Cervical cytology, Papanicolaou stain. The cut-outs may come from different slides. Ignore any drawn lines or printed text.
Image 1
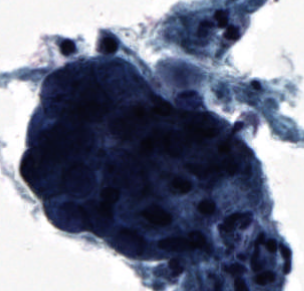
Read as endometrial cells.
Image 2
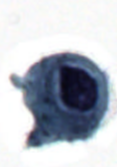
This shows ASC-H.
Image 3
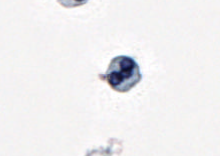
This shows neutrophil(s).
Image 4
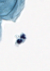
The finding here is neutrophil(s).
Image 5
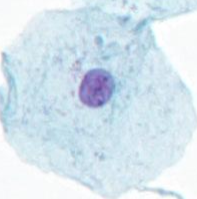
Seen here: intermediate squamous cell(s) (category: normal cellular component).
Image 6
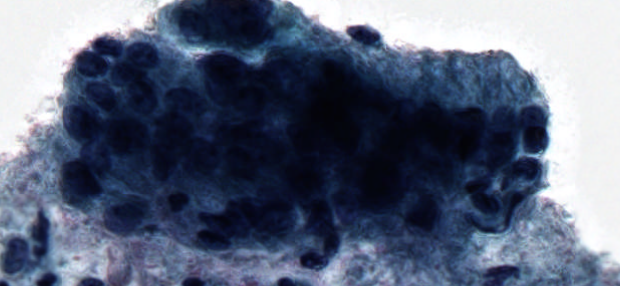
The finding here is endocervical cell(s).